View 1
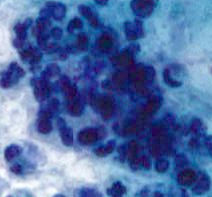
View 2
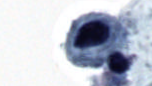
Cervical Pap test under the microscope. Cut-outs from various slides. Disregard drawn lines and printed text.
View 1: polymorphonuclear neutrophil(s)
View 2: HSIL